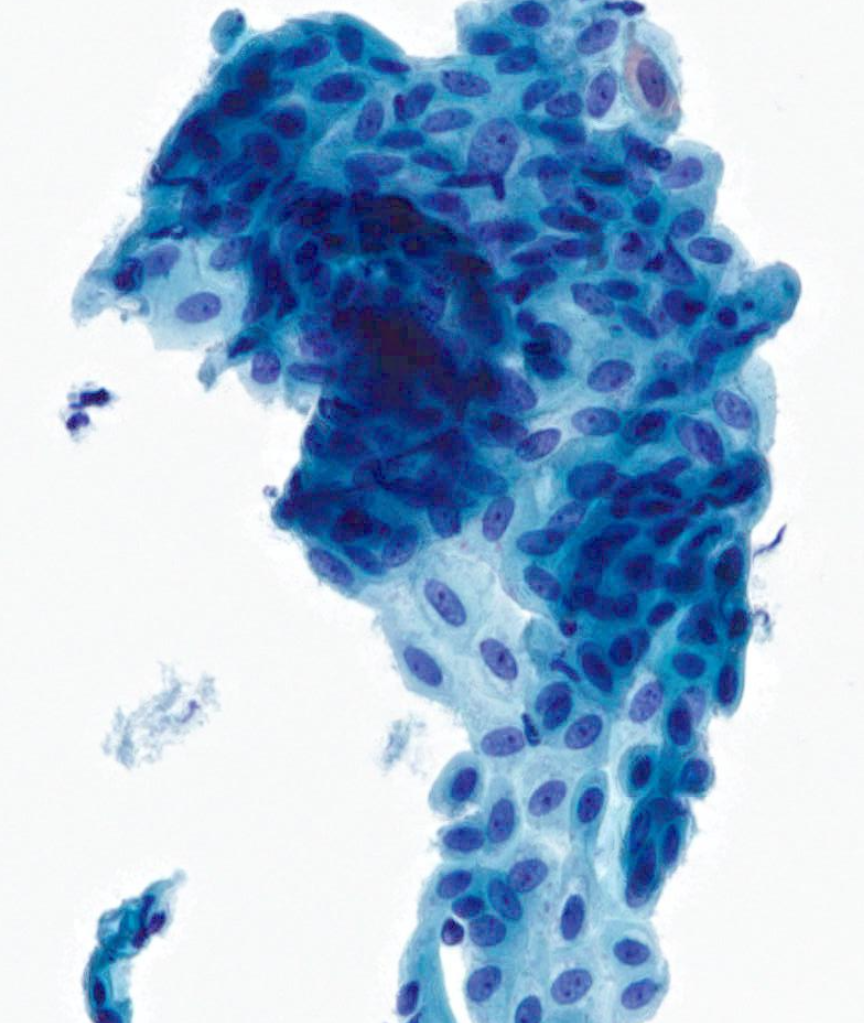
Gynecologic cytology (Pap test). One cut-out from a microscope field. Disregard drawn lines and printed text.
Parabasal cell(s).